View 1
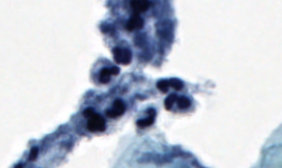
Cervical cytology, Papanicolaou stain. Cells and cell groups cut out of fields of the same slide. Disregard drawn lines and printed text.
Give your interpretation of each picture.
The finding here is polymorphonuclear neutrophil(s).
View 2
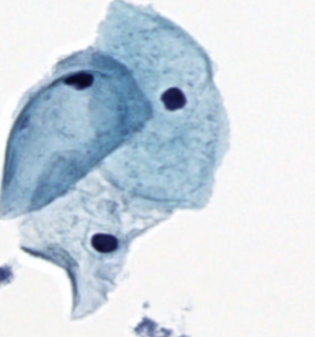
Superficial squamous cell(s).
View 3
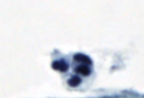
Interpretation: polymorphonuclear neutrophil(s).
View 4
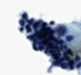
Interpretation: polymorphonuclear neutrophil(s).